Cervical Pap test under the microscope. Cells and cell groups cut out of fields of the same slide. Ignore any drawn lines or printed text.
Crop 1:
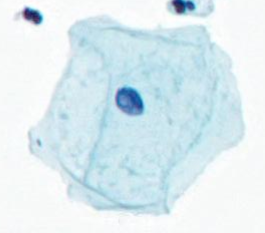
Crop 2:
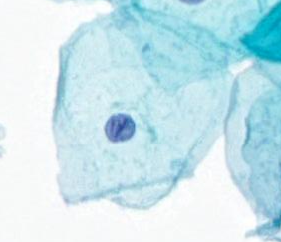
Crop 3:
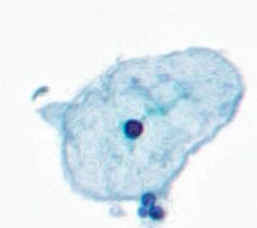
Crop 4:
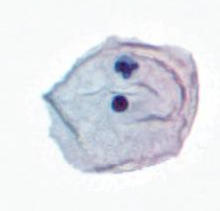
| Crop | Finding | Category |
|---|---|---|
| 1 | intermediate squamous cell(s) | normal cellular component |
| 2 | intermediate squamous cell(s) | normal cellular component |
| 3 | superficial squamous cell(s) | normal cellular component |
| 4 | superficial squamous cell(s) | normal cellular component |